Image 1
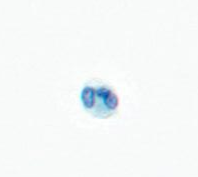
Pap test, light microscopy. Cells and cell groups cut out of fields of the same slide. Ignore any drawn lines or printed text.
Finding: neutrophil(s)
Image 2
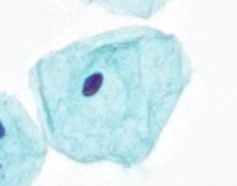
Finding: superficial squamous cell(s)
Category: normal cellular component
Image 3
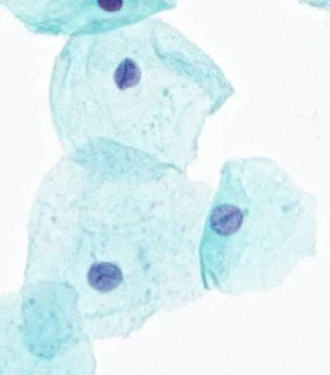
Finding: intermediate squamous cell(s)
Category: normal cellular component
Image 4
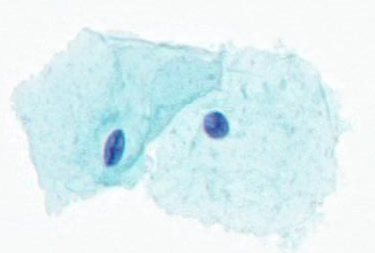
Finding: intermediate squamous cell(s)
Category: normal cellular component
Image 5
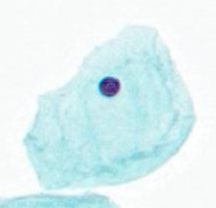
Finding: superficial squamous cell(s)
Category: normal cellular component